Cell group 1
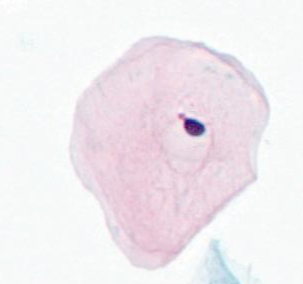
Cervical cytology, Papanicolaou stain.
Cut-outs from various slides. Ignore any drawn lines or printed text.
Superficial squamous cell(s). Category: normal cellular component.
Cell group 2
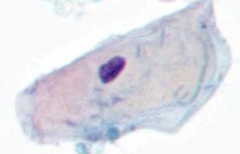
This shows superficial squamous cell(s).
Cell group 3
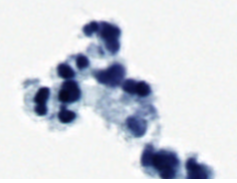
The finding here is polymorphonuclear neutrophil(s).
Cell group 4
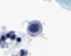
HSIL.